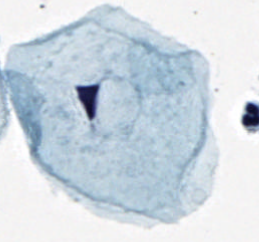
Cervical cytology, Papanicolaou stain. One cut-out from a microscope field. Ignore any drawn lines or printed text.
Finding: superficial squamous cell(s)
Category: normal cellular component